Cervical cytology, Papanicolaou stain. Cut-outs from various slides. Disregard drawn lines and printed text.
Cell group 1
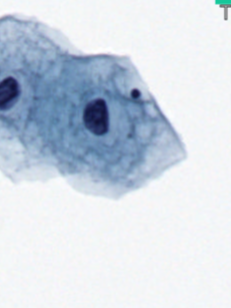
Intermediate squamous cell(s).
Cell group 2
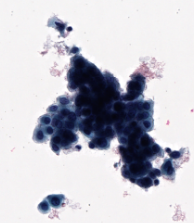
The finding here is parabasal cell(s).